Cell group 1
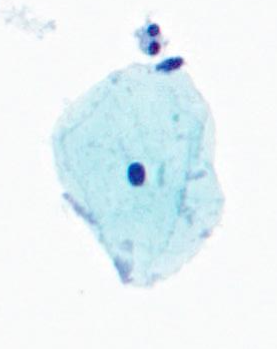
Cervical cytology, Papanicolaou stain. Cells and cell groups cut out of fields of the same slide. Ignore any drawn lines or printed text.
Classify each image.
Superficial squamous cell(s).
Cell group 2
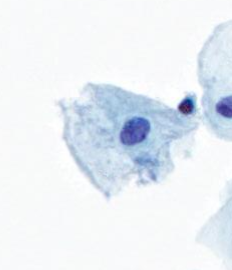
Intermediate squamous cell(s). Category: normal cellular component.
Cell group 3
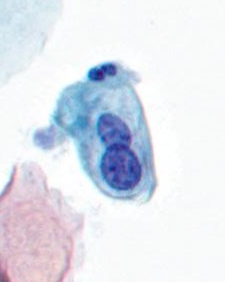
This shows ASC-H.
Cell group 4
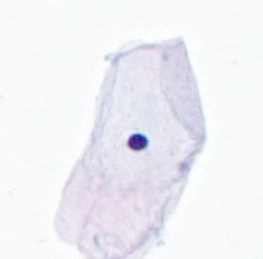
Interpretation: superficial squamous cell(s).
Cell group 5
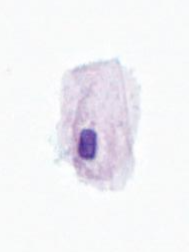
Keratotic change. Category: non-neoplastic finding.